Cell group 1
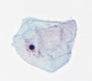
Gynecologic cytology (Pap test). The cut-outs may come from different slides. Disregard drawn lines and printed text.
Seen here: superficial squamous cell(s) (category: normal cellular component).
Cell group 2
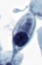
The finding here is high-grade squamous intraepithelial lesion (HSIL).